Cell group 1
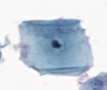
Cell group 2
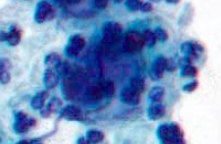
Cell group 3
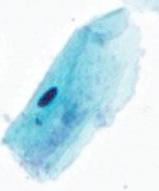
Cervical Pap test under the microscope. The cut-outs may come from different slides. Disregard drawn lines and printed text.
Cell group 1: intermediate squamous cell(s)
Cell group 2: cell(s) infected with herpes simplex virus (HSV)
Cell group 3: superficial squamous cell(s)